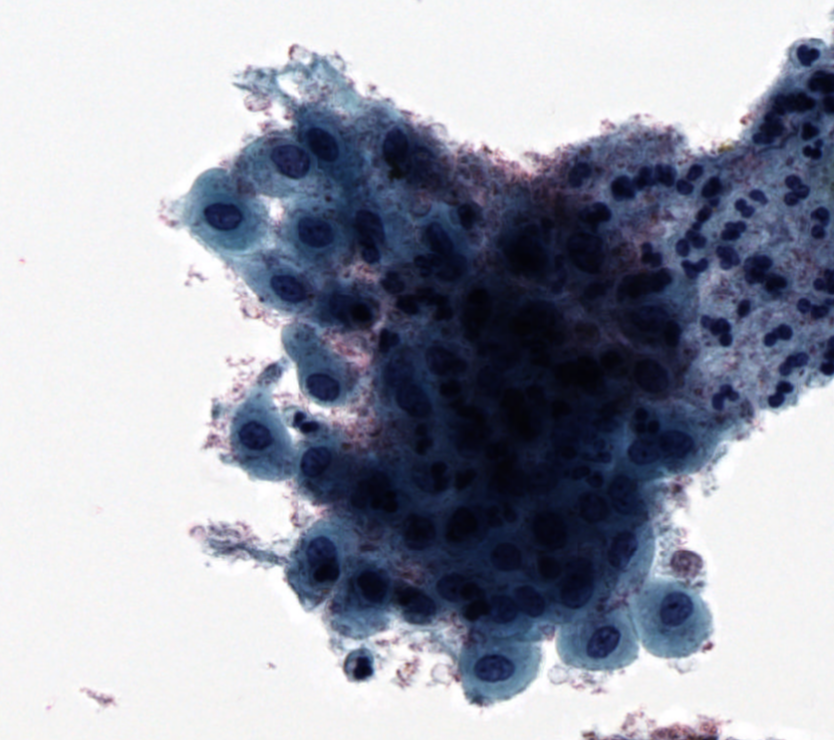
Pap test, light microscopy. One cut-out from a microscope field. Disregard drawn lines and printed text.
Finding: parabasal cell(s)
Category: normal cellular component